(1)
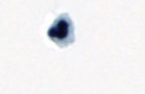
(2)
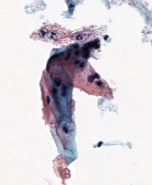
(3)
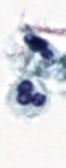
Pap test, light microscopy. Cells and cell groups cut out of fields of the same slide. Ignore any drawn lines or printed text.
{"image_1": "neutrophil(s)", "image_2": "keratotic change", "image_3": "neutrophil(s)"}